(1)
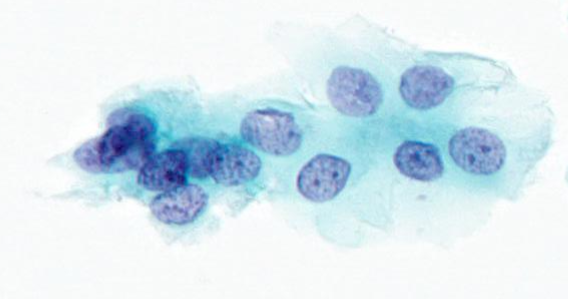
Cervical Pap test under the microscope.
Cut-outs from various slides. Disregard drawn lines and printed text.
Finding: LSIL
Category: epithelial cell abnormality, squamous
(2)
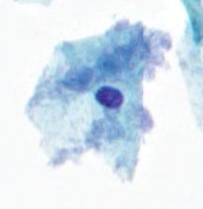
Finding: Gardnerella vaginalis (shift in flora suggestive of bacterial vaginosis)
Category: organism
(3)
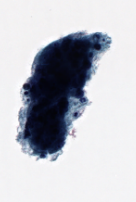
Finding: atypical glandular cells, NOS
Category: epithelial cell abnormality, glandular
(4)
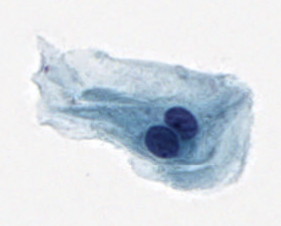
Finding: intermediate squamous cell(s)
Category: normal cellular component